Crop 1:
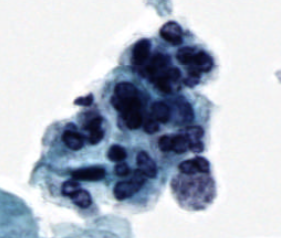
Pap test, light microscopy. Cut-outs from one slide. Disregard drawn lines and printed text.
Finding: neutrophil(s)
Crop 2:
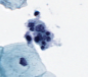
Finding: neutrophil(s)
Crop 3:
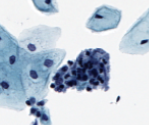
Finding: neutrophil(s)